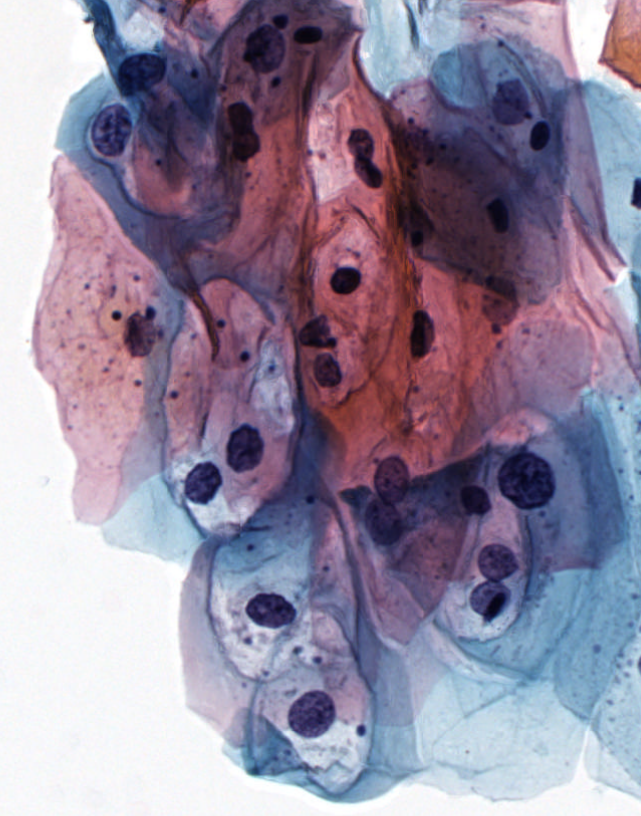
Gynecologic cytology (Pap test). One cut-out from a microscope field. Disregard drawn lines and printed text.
{"finding": "LSIL", "category": "epithelial cell abnormality, squamous"}